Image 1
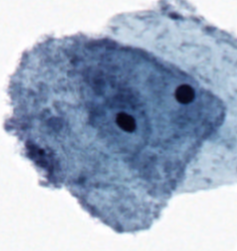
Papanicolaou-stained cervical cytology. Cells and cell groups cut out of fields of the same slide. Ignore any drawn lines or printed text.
Read as Gardnerella vaginalis (shift in flora suggestive of bacterial vaginosis).
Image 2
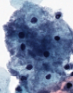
Gardnerella vaginalis (shift in flora suggestive of bacterial vaginosis). Category: organism.
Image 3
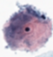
Interpretation: Gardnerella vaginalis (shift in flora suggestive of bacterial vaginosis).
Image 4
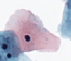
This shows superficial squamous cell(s).
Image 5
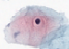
This shows squamous cell(s) with repair.
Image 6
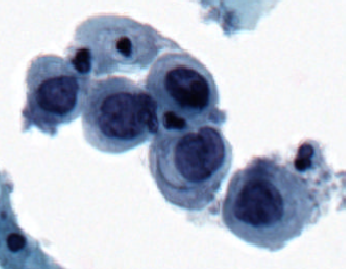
HSIL.
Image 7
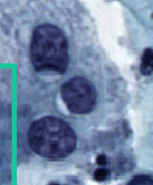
The finding here is ASC-H.
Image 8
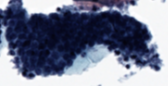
Endocervical glandular cell(s).